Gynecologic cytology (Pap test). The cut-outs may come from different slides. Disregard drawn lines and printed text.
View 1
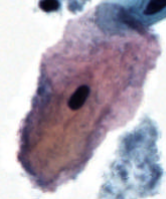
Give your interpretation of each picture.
Seen here: superficial squamous cell(s) (category: normal cellular component).
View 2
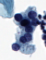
Read as atypical squamous cells, cannot exclude HSIL (ASC-H).
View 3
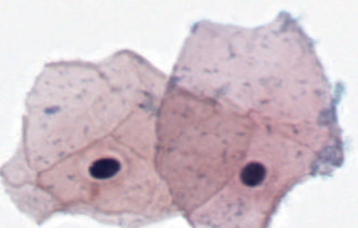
Superficial squamous cell(s).